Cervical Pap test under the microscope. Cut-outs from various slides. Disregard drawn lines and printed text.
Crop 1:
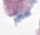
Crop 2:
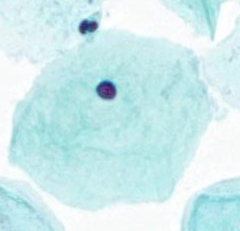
Crop 1: Trichomonas vaginalis
Crop 2: superficial squamous cell(s)